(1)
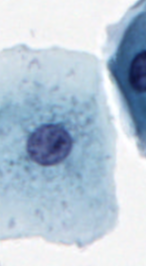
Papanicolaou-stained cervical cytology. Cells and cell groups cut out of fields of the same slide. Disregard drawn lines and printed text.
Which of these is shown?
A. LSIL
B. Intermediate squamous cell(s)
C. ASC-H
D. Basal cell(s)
B. Intermediate squamous cell(s)
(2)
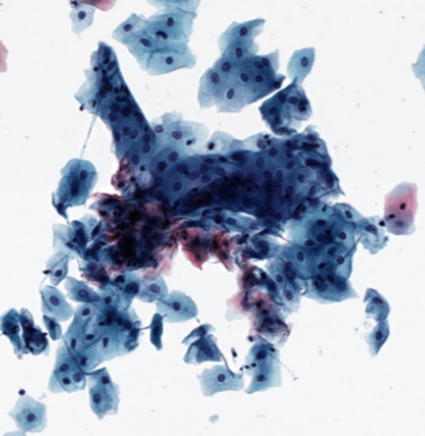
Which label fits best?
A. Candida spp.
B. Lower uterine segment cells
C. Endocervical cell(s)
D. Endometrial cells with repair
A. Candida spp.